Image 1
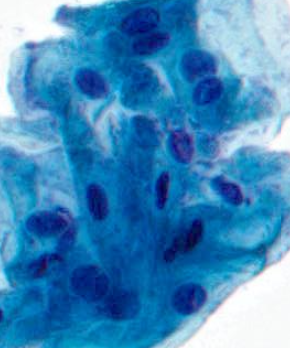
Gynecologic cytology (Pap test).
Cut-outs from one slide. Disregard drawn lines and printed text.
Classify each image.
Seen here: ASC-US (category: epithelial cell abnormality, squamous).
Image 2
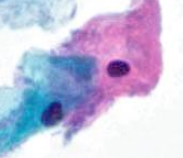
Seen here: superficial squamous cell(s) (category: normal cellular component).
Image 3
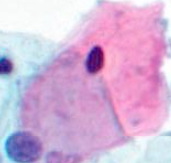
The finding here is superficial squamous cell(s).
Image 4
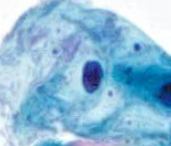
Superficial squamous cell(s). Category: normal cellular component.
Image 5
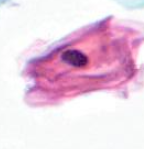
Read as superficial squamous cell(s).
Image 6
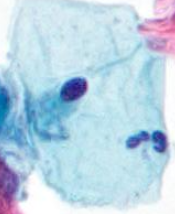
Read as superficial squamous cell(s).